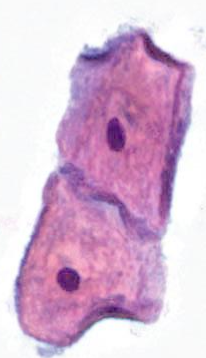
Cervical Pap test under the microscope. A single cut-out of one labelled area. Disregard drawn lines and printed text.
{"finding": "superficial squamous cell(s)", "category": "normal cellular component"}